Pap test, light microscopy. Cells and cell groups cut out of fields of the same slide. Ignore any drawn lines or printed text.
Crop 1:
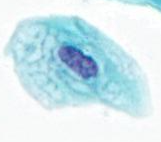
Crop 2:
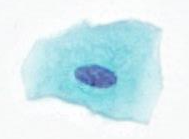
Crop 1: intermediate squamous cell(s)
Crop 2: intermediate squamous cell(s)